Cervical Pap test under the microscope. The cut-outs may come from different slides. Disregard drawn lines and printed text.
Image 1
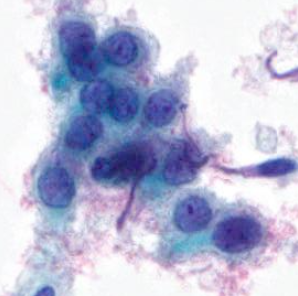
{"finding": "endocervical cell(s)", "category": "normal cellular component"}
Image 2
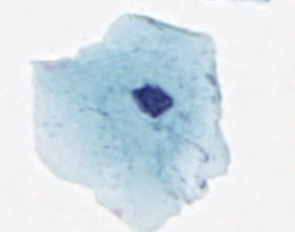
{"finding": "intermediate squamous cell(s)", "category": "normal cellular component"}
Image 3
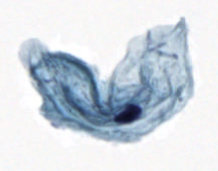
{"finding": "superficial squamous cell(s)", "category": "normal cellular component"}